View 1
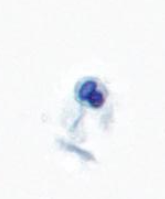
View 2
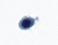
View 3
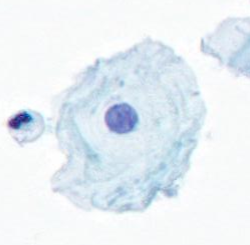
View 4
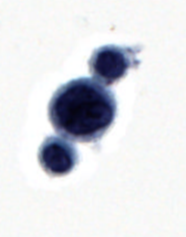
Cervical Pap test under the microscope.
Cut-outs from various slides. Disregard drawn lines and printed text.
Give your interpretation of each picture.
View 1: neutrophil(s)
View 2: atypical squamous cells, cannot exclude HSIL (ASC-H)
View 3: intermediate squamous cell(s)
View 4: high-grade squamous intraepithelial lesion (HSIL)